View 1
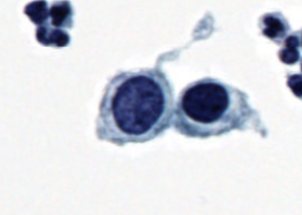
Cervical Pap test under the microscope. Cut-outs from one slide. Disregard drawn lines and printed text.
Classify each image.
This shows ASC-H.
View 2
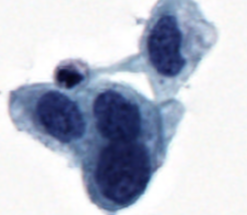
The finding here is HSIL.
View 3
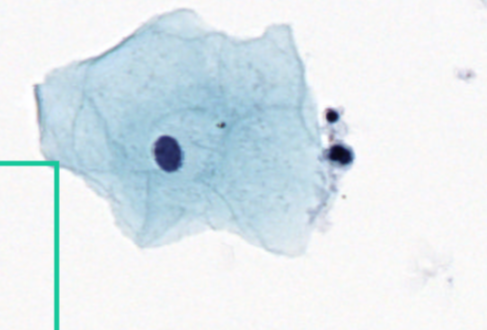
Superficial squamous cell(s). Category: normal cellular component.
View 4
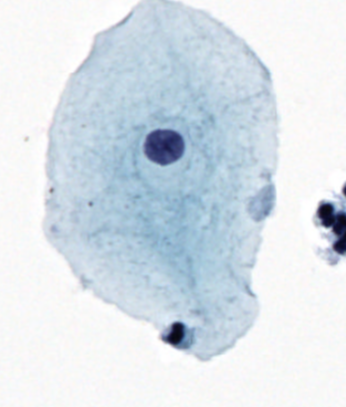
Interpretation: intermediate squamous cell(s).
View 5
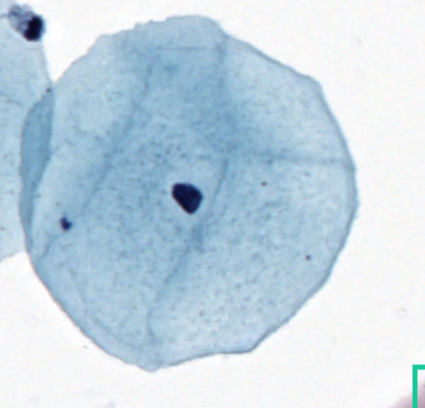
Superficial squamous cell(s). Category: normal cellular component.
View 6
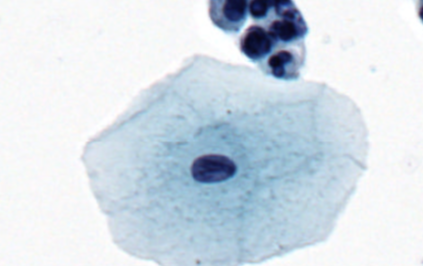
Seen here: intermediate squamous cell(s) (category: normal cellular component).